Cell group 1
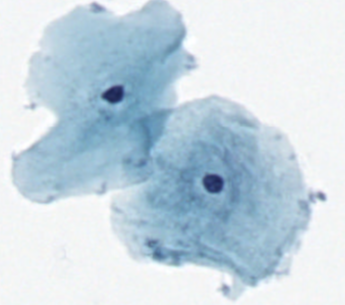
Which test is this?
Pap test, light microscopy.
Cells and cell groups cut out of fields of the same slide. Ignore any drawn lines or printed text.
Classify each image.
Interpretation: superficial squamous cell(s).
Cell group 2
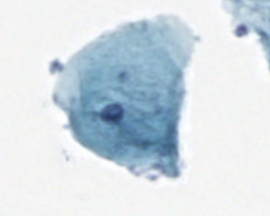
Read as superficial squamous cell(s).
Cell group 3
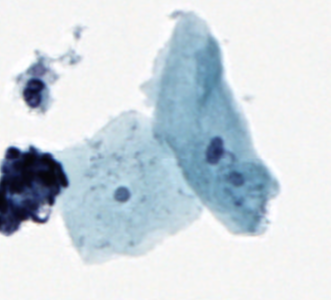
Superficial squamous cell(s).
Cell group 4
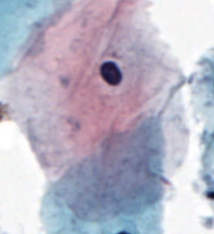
Superficial squamous cell(s).